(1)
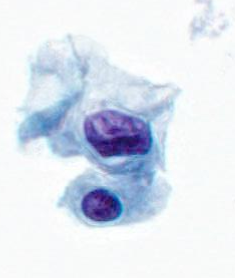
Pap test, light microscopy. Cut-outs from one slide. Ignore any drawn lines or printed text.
Read as low-grade squamous intraepithelial lesion (LSIL).
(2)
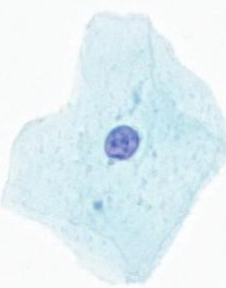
The finding here is intermediate squamous cell(s).
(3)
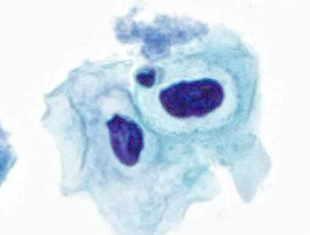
The finding here is low-grade squamous intraepithelial lesion (LSIL).